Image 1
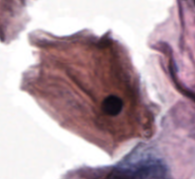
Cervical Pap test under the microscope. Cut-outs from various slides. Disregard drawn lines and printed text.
Seen here: superficial squamous cell(s) (category: normal cellular component).
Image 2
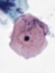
Read as superficial squamous cell(s).
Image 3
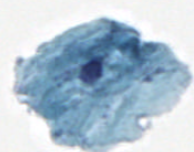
Seen here: superficial squamous cell(s) (category: normal cellular component).
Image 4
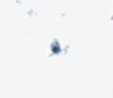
Seen here: Trichomonas vaginalis (category: organism).
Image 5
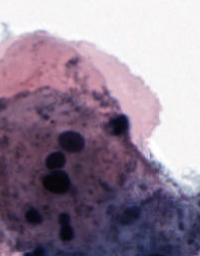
This shows superficial squamous cell(s).
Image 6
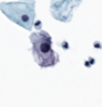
The finding here is low-grade squamous intraepithelial lesion (LSIL).